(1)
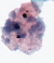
Cervical cytology, Papanicolaou stain.
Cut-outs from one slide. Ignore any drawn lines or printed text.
Seen here: Gardnerella vaginalis (shift in flora suggestive of bacterial vaginosis) (category: organism).
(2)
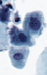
Read as ASC-H.
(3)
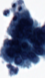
Seen here: endocervical cell(s) (category: normal cellular component).
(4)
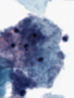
Gardnerella vaginalis (shift in flora suggestive of bacterial vaginosis).
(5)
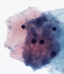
Superficial squamous cell(s). Category: normal cellular component.